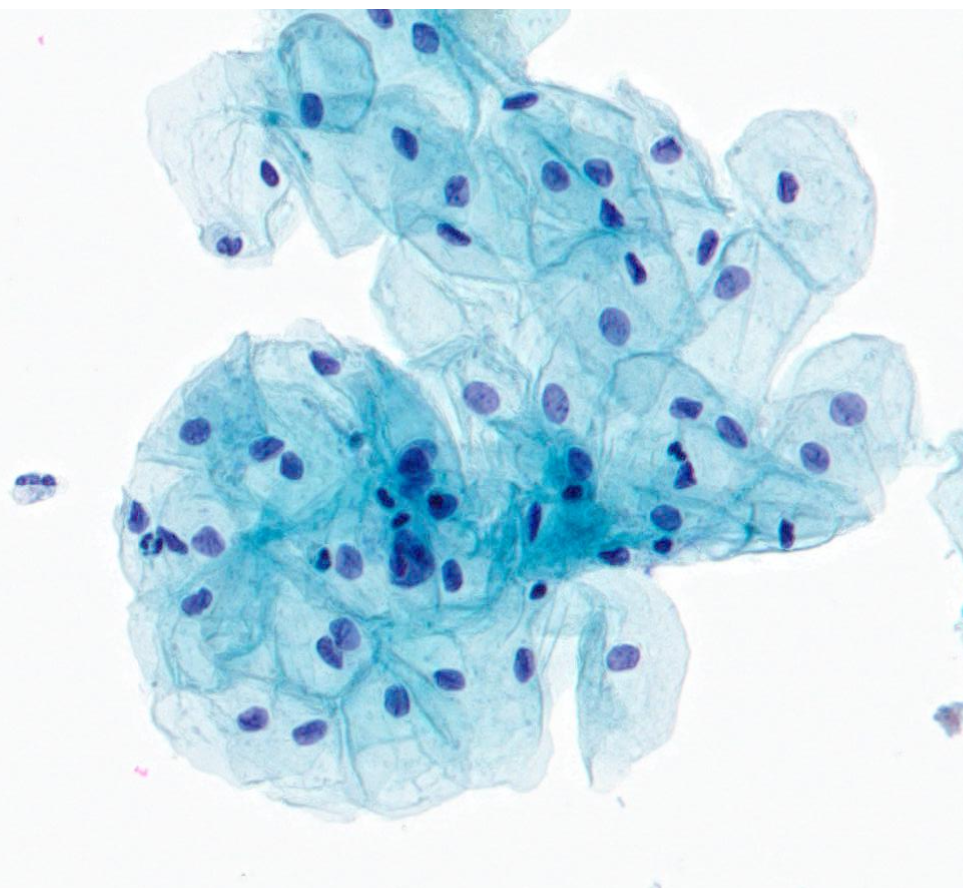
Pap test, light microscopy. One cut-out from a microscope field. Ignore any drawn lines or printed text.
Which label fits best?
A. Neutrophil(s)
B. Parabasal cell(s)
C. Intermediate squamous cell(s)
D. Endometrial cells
C. Intermediate squamous cell(s)